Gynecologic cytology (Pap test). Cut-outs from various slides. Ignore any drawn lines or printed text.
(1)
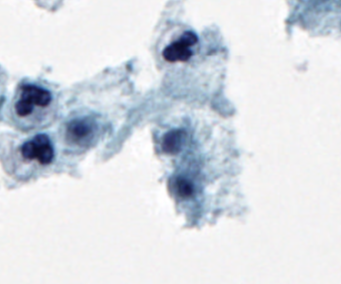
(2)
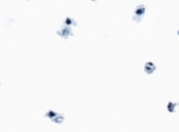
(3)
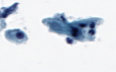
Image 1: Trichomonas vaginalis
Image 2: polymorphonuclear neutrophil(s)
Image 3: polymorphonuclear neutrophil(s)